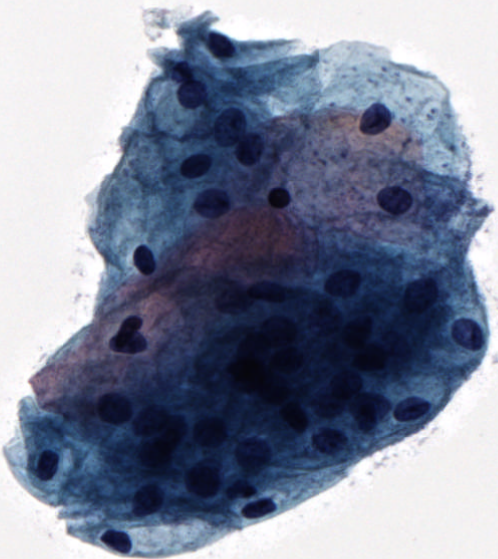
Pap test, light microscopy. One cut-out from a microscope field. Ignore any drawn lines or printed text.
Seen here: ASC-US (category: epithelial cell abnormality, squamous).